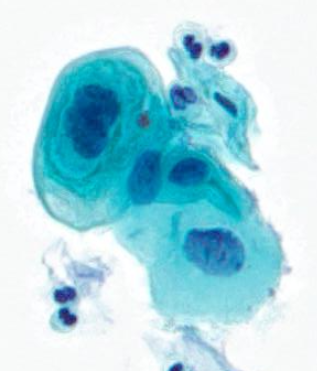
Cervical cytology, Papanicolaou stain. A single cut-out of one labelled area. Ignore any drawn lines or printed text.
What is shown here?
The finding here is atypical squamous cells, cannot exclude HSIL (ASC-H).